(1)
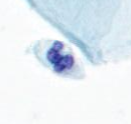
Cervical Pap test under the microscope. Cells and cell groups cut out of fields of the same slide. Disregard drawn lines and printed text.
Interpretation: neutrophil(s).
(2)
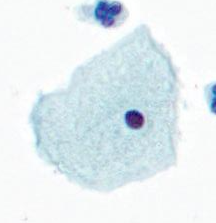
Superficial squamous cell(s). Category: normal cellular component.
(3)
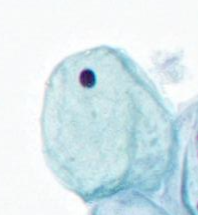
Superficial squamous cell(s).
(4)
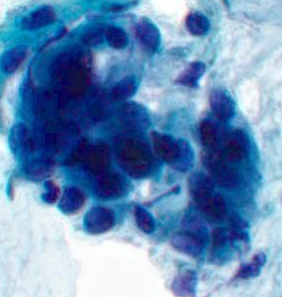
The finding here is endocervical cell(s).